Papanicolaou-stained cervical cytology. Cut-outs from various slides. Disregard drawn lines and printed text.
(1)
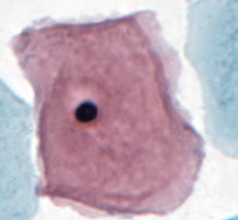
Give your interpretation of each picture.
Seen here: superficial squamous cell(s) (category: normal cellular component).
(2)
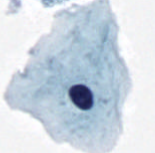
The finding here is superficial squamous cell(s).
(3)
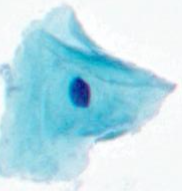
Superficial squamous cell(s).
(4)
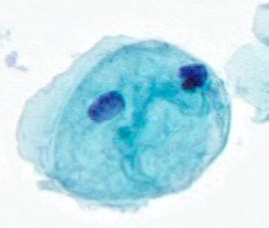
Read as intermediate squamous cell(s).
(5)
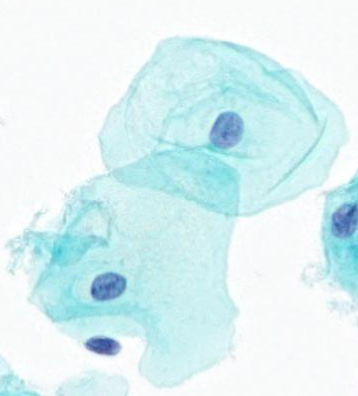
Read as intermediate squamous cell(s).
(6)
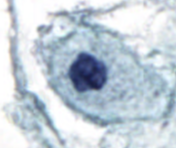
Interpretation: intermediate squamous cell(s).